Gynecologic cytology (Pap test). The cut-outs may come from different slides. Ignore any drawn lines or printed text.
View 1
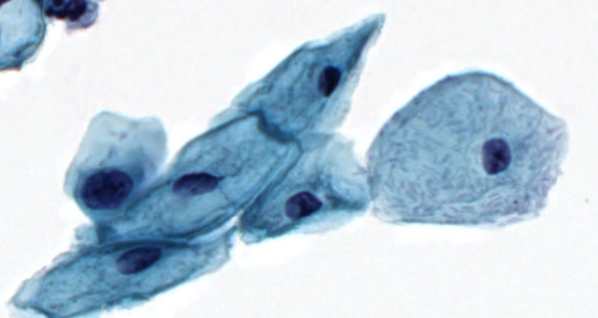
The finding here is intermediate squamous cell(s).
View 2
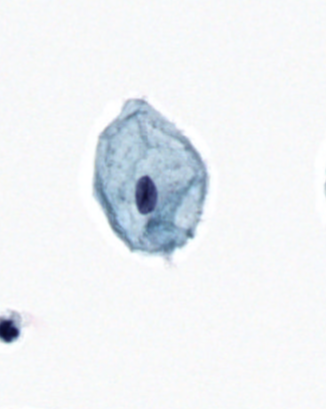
Interpretation: intermediate squamous cell(s).
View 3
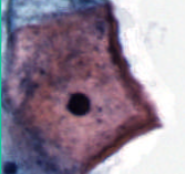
Interpretation: superficial squamous cell(s).
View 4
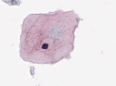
Superficial squamous cell(s).
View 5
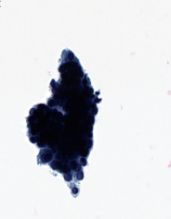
Interpretation: endometrial cells.